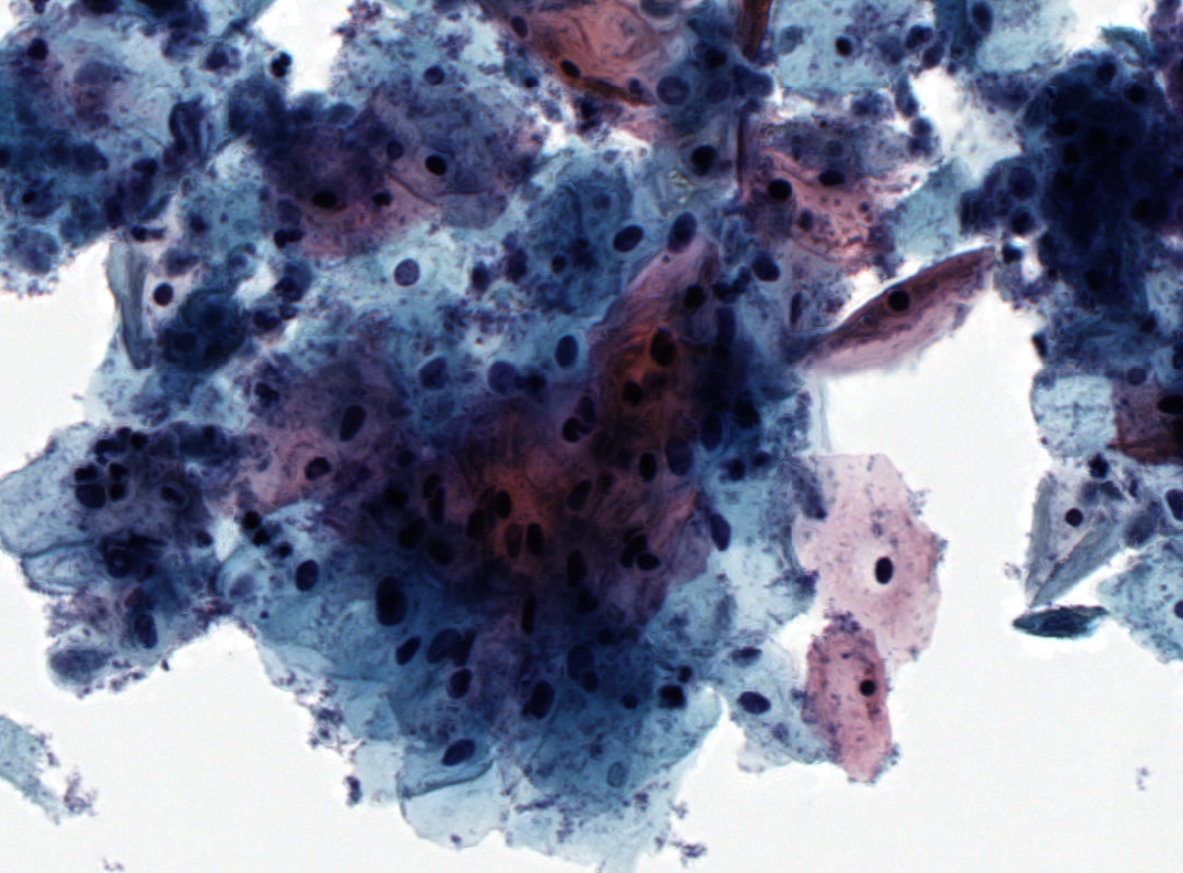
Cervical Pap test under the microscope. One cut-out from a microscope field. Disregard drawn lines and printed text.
{"finding": "Gardnerella vaginalis", "category": "organism"}